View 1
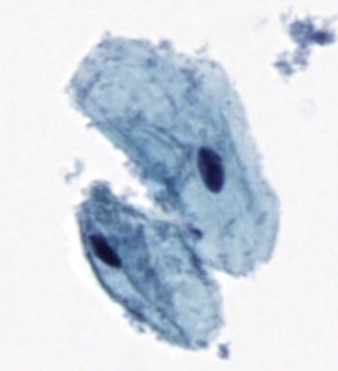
Papanicolaou-stained cervical cytology.
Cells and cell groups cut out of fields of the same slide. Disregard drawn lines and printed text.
This shows Gardnerella vaginalis.
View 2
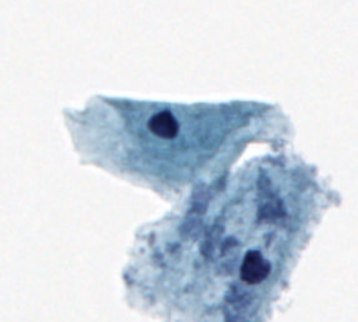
Seen here: superficial squamous cell(s) (category: normal cellular component).
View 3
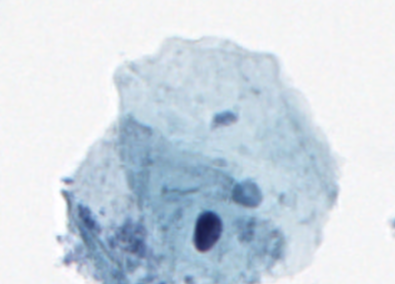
Read as intermediate squamous cell(s).
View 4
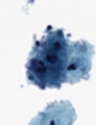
Gardnerella vaginalis. Category: organism.
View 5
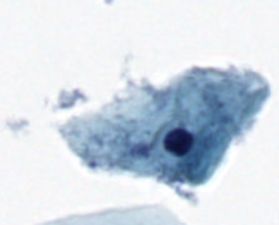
Read as intermediate squamous cell(s).